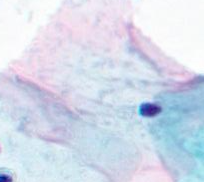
Cervical Pap test under the microscope.
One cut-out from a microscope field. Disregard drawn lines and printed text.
{"finding": "superficial squamous cell(s)", "category": "normal cellular component"}